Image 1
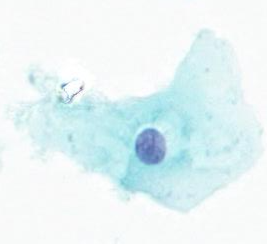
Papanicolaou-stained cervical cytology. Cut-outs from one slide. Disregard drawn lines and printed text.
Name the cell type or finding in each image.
This shows intermediate squamous cell(s).
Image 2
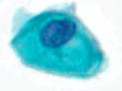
Parabasal cell(s).
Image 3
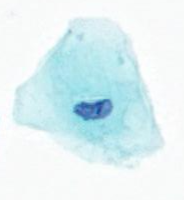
This shows intermediate squamous cell(s).
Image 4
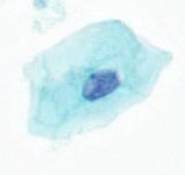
This shows intermediate squamous cell(s).